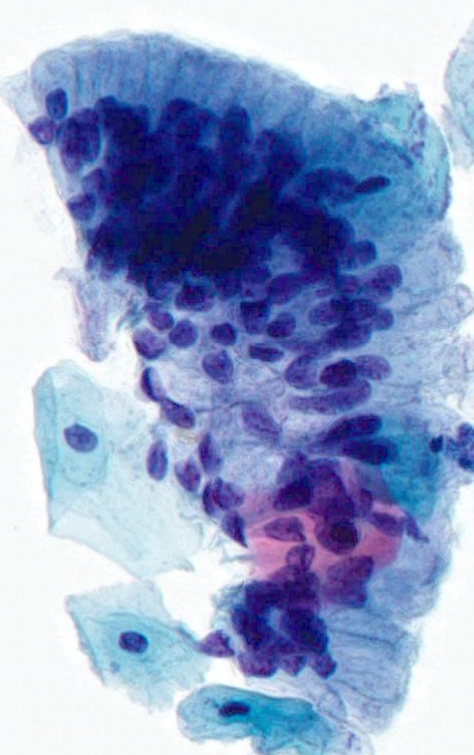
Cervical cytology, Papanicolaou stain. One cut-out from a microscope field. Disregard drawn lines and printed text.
The finding here is endocervical glandular cell(s).